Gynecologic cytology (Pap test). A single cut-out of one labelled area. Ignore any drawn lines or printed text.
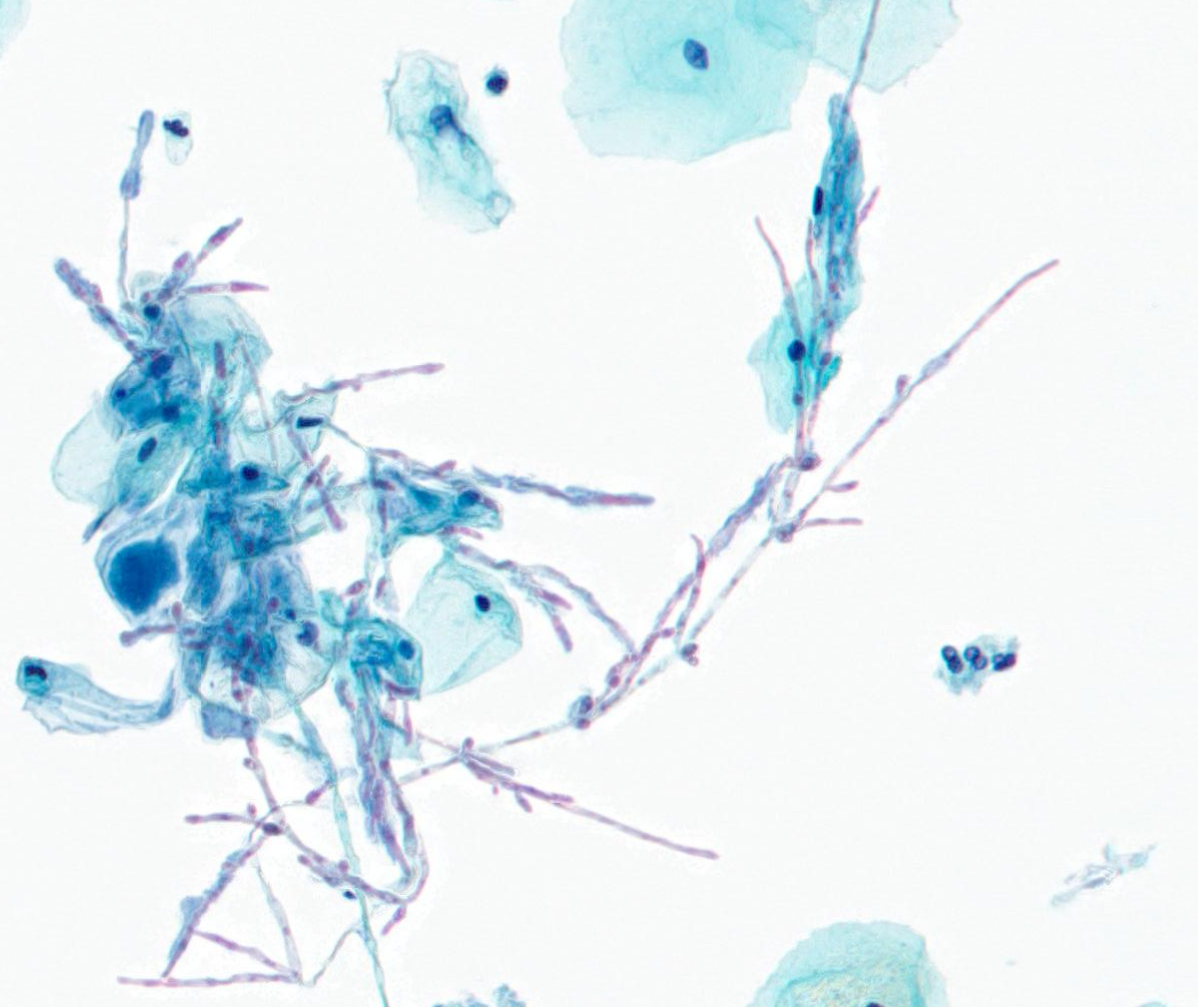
{"finding": "Candida spp.", "category": "organism"}